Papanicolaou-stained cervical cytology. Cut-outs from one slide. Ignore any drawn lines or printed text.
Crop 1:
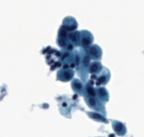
ASC-H. Category: epithelial cell abnormality, squamous.
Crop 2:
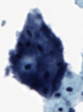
Gardnerella vaginalis (shift in flora suggestive of bacterial vaginosis).
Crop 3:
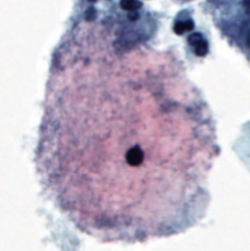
Gardnerella vaginalis (shift in flora suggestive of bacterial vaginosis).
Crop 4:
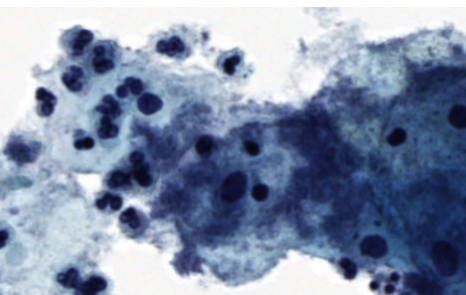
Seen here: Gardnerella vaginalis (shift in flora suggestive of bacterial vaginosis) (category: organism).